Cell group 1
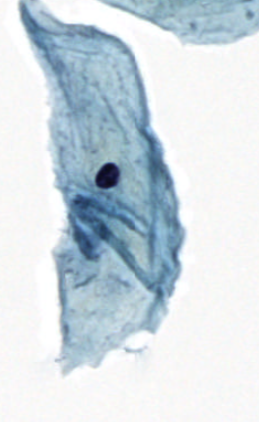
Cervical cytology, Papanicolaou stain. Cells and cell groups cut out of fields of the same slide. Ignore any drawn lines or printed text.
Read as superficial squamous cell(s).
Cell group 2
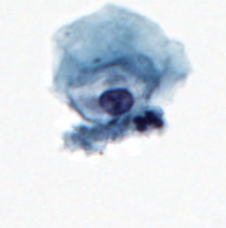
Interpretation: LSIL.
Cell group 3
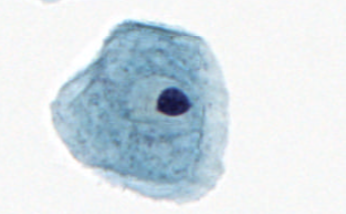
The finding here is intermediate squamous cell(s).
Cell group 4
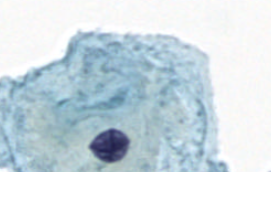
Intermediate squamous cell(s). Category: normal cellular component.
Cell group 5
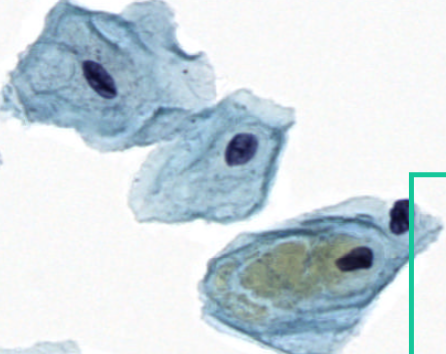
Seen here: intermediate squamous cell(s) (category: normal cellular component).